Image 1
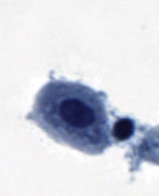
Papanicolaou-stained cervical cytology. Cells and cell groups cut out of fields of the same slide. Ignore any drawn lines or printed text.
Finding: parabasal cell(s)
Category: normal cellular component
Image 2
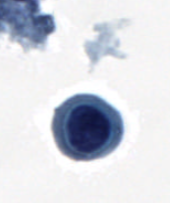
Finding: ASC-H
Category: epithelial cell abnormality, squamous